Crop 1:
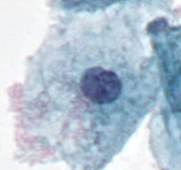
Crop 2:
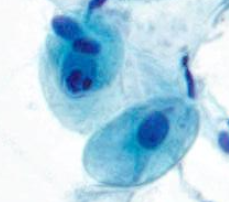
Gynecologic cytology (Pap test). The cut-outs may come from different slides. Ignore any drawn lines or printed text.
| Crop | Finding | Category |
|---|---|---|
| 1 | intermediate squamous cell(s) | normal cellular component |
| 2 | squamous metaplasia | non-neoplastic finding |